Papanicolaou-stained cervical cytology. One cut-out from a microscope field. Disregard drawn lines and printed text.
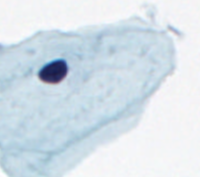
Finding: superficial squamous cell(s)
Category: normal cellular component